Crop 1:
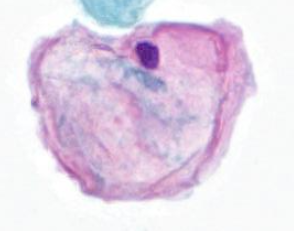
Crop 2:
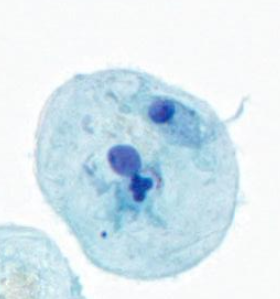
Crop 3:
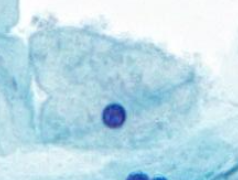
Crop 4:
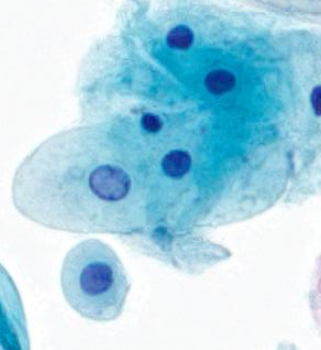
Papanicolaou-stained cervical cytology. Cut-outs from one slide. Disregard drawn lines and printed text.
Crop 1: superficial squamous cell(s)
Crop 2: intermediate squamous cell(s)
Crop 3: superficial squamous cell(s)
Crop 4: squamous metaplasia